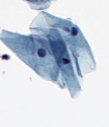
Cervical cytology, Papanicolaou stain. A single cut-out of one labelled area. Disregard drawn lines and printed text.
Finding: intermediate squamous cell(s)
Category: normal cellular component